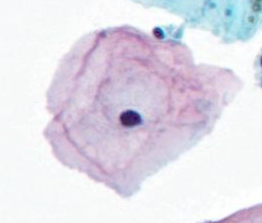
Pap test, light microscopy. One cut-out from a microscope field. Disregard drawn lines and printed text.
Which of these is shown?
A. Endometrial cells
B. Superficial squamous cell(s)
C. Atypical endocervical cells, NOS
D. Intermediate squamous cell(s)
B. Superficial squamous cell(s)